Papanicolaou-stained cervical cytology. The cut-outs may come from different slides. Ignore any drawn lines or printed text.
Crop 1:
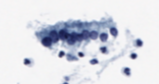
Read as endocervical cell(s).
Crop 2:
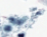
Seen here: Trichomonas vaginalis (category: organism).
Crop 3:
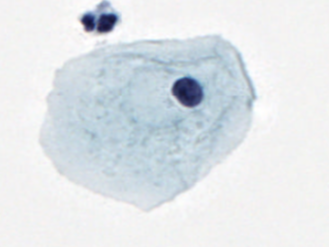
Superficial squamous cell(s).
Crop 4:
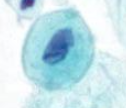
ASC-H. Category: epithelial cell abnormality, squamous.
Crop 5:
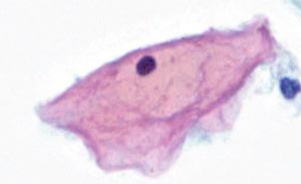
Interpretation: superficial squamous cell(s).
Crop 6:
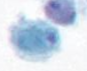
Trichomonas vaginalis. Category: organism.